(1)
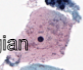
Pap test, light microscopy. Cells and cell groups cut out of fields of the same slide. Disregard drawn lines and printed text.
Finding: superficial squamous cell(s)
Category: normal cellular component
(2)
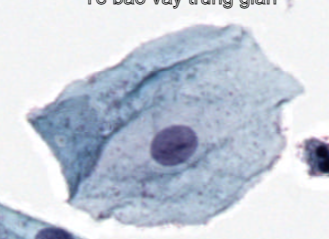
Finding: intermediate squamous cell(s)
Category: normal cellular component
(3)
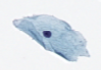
Finding: intermediate squamous cell(s)
Category: normal cellular component
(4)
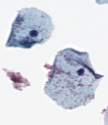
Finding: intermediate squamous cell(s)
Category: normal cellular component
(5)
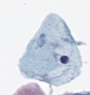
Finding: intermediate squamous cell(s)
Category: normal cellular component
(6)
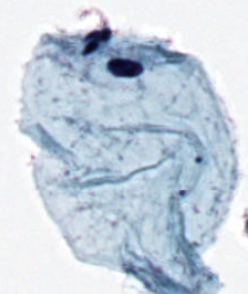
Finding: superficial squamous cell(s)
Category: normal cellular component